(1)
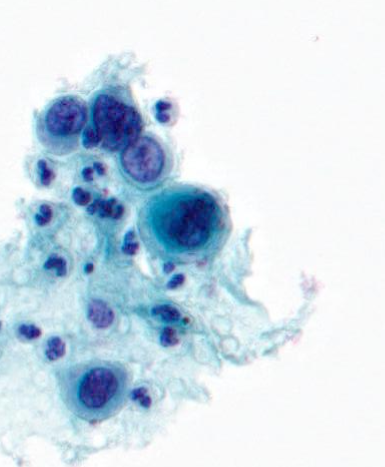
Pap test, light microscopy.
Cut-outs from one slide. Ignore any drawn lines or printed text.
Read as squamous cell carcinoma.
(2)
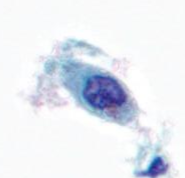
This shows HSIL.
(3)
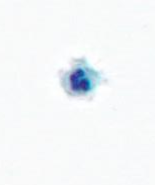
The finding here is neutrophil(s).
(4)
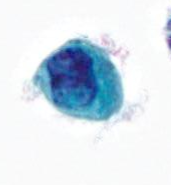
Interpretation: HSIL.
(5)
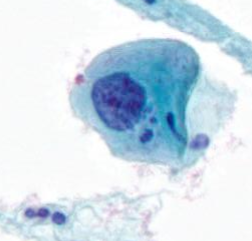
LSIL. Category: epithelial cell abnormality, squamous.
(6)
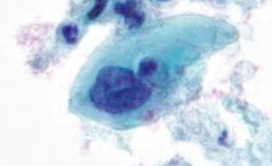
Seen here: squamous cell carcinoma (category: epithelial cell abnormality, squamous).